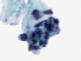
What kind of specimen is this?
Gynecologic cytology (Pap test).
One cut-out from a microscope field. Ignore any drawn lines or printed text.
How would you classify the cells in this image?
This shows neutrophil(s).